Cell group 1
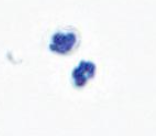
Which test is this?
Cervical cytology, Papanicolaou stain.
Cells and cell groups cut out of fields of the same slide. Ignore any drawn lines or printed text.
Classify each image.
Polymorphonuclear neutrophil(s).
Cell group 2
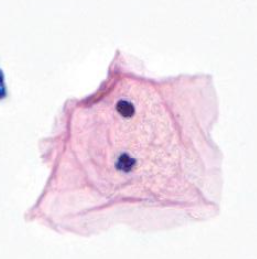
The finding here is superficial squamous cell(s).
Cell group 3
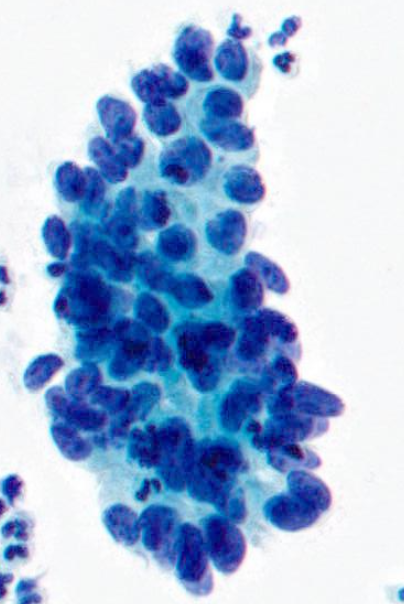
The finding here is atypical endocervical cells, favor neoplastic.
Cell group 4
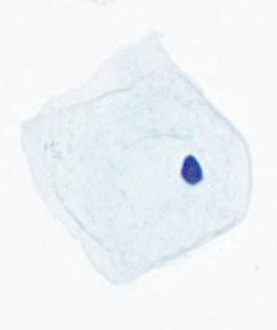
Superficial squamous cell(s). Category: normal cellular component.